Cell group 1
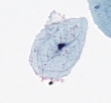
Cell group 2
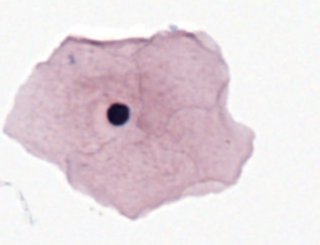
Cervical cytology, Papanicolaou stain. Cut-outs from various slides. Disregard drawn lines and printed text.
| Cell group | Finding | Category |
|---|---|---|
| 1 | intermediate squamous cell(s) | normal cellular component |
| 2 | superficial squamous cell(s) | normal cellular component |